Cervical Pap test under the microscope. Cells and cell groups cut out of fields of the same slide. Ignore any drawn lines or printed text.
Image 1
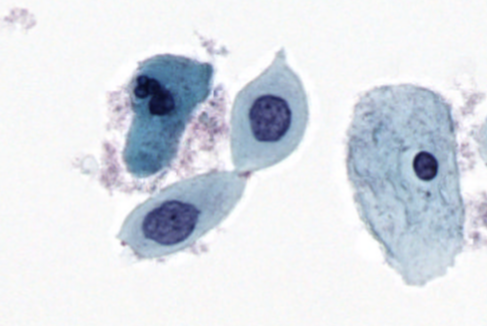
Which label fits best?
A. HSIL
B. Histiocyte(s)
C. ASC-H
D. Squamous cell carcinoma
A. HSIL
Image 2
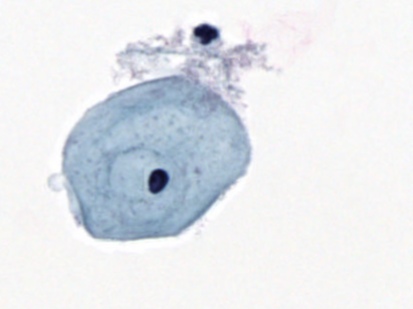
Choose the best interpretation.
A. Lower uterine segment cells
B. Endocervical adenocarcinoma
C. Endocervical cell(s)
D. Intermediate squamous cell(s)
D. Intermediate squamous cell(s)